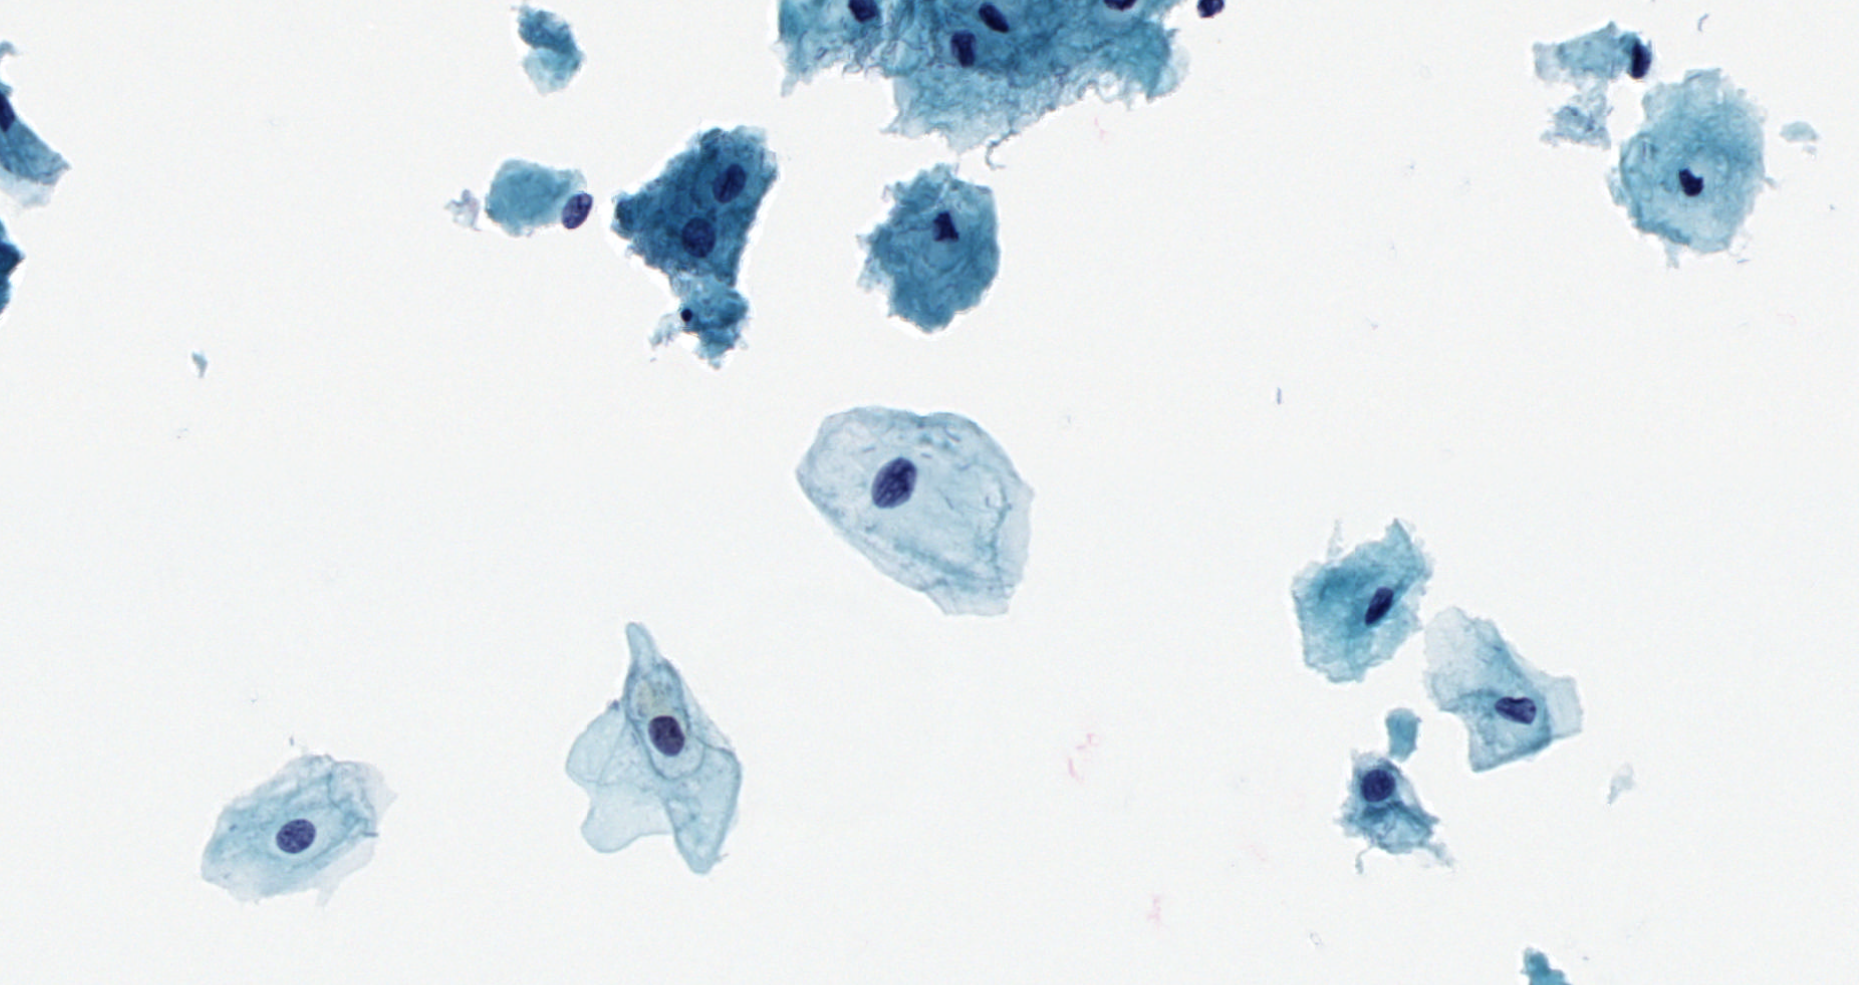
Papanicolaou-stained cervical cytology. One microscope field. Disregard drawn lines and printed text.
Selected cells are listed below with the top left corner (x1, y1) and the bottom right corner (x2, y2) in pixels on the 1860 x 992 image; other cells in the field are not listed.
Intermediate squamous cell(s) at x1=758, y1=348, x2=1093, y2=642